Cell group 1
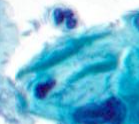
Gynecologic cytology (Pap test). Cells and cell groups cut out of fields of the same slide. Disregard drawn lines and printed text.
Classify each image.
Seen here: superficial squamous cell(s) (category: normal cellular component).
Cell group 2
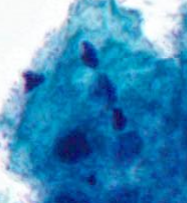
The finding here is Gardnerella vaginalis.
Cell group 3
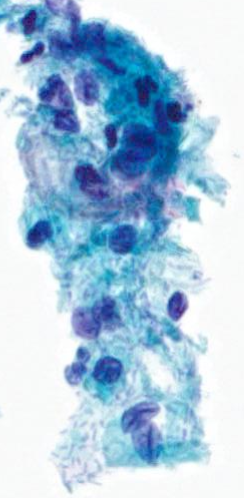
Intermediate squamous cell(s). Category: normal cellular component.
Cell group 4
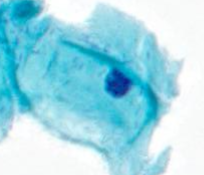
Read as superficial squamous cell(s).
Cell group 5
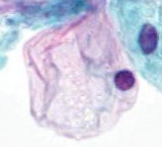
Read as superficial squamous cell(s).